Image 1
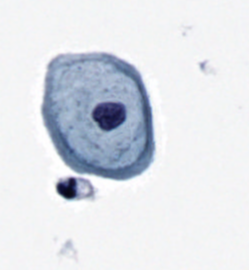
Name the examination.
Gynecologic cytology (Pap test).
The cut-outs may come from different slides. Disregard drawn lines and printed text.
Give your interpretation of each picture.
Squamous metaplasia.
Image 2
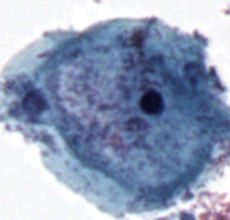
Read as superficial squamous cell(s).
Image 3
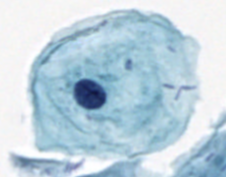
Read as intermediate squamous cell(s).